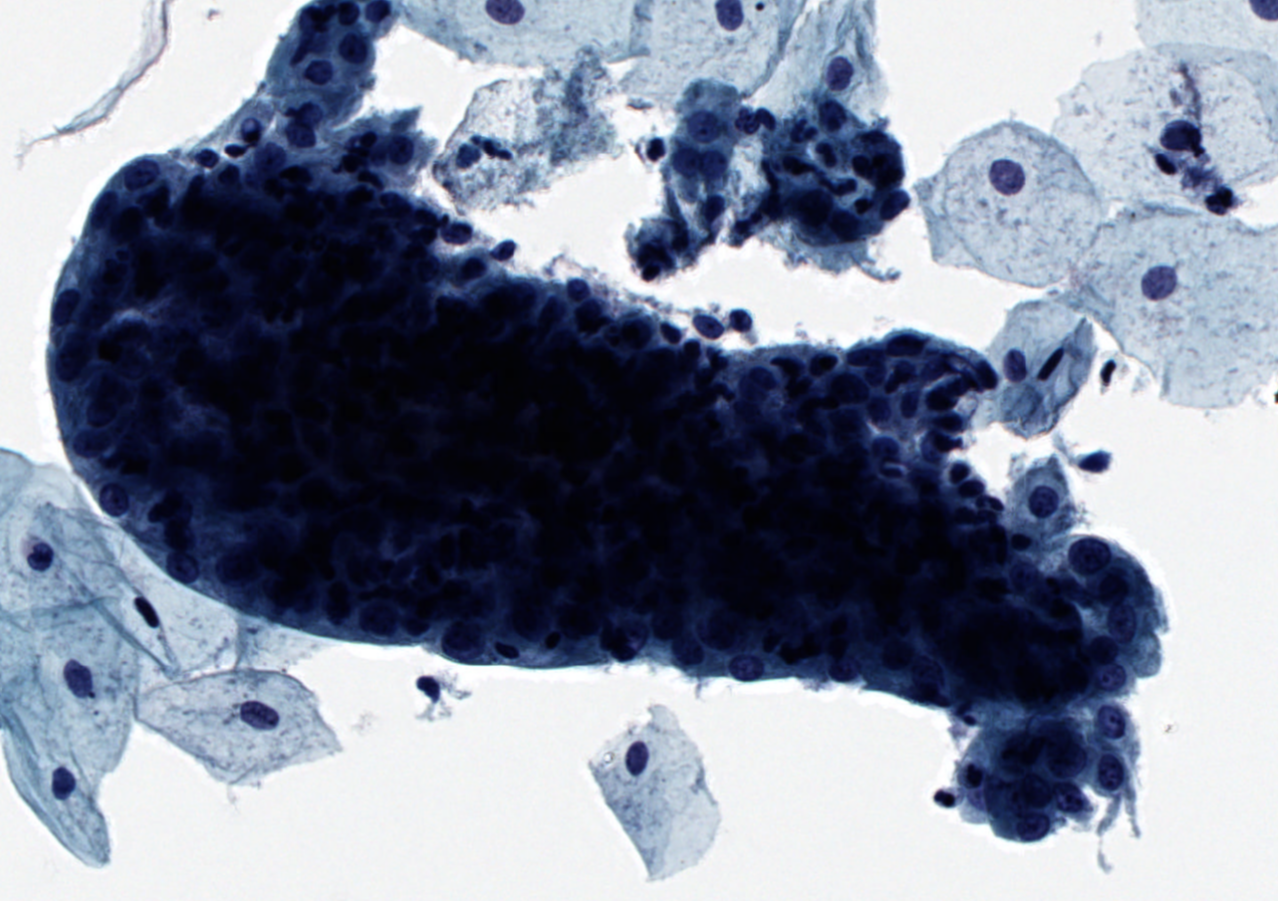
Cervical cytology, Papanicolaou stain.
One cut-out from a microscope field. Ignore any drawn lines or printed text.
Finding: parabasal cell(s)
Category: normal cellular component